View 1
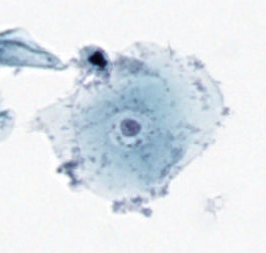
Gynecologic cytology (Pap test).
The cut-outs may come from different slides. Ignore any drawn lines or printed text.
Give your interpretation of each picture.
Read as squamous cell(s) with a perinuclear halo.
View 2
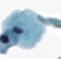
Seen here: intermediate squamous cell(s) (category: normal cellular component).
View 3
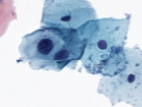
Interpretation: ASC-US.